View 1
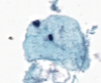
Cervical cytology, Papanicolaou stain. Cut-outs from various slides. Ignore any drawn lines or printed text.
{"finding": "Gardnerella vaginalis", "category": "organism"}
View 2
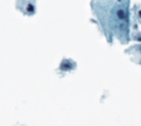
{"finding": "Trichomonas vaginalis", "category": "organism"}
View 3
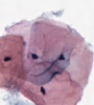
{"finding": "superficial squamous cell(s)", "category": "normal cellular component"}